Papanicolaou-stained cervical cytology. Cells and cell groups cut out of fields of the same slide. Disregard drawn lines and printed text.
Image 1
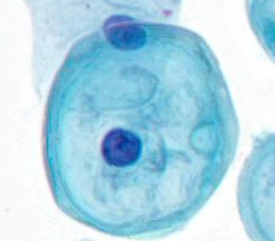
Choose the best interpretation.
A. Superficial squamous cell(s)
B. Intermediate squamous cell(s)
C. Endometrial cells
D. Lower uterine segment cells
B. Intermediate squamous cell(s)
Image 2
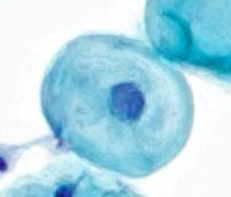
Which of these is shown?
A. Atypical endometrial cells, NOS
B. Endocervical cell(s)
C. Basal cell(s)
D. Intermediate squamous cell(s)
D. Intermediate squamous cell(s)
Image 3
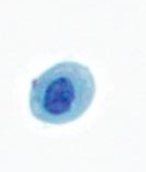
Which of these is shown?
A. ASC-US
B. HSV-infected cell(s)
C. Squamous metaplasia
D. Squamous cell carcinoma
C. Squamous metaplasia